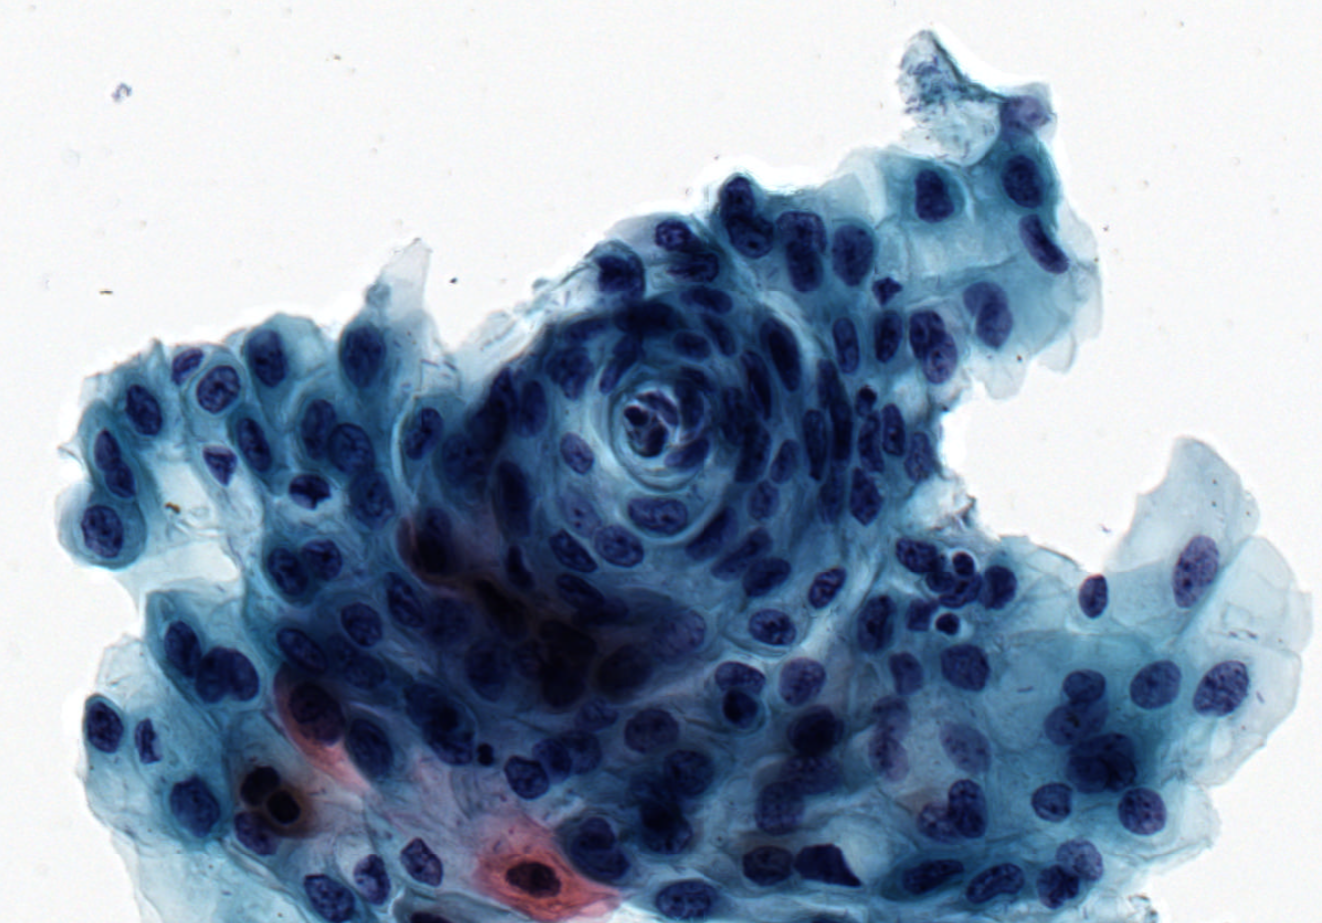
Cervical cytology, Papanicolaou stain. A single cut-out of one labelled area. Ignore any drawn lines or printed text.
{"finding": "LSIL", "category": "epithelial cell abnormality, squamous"}